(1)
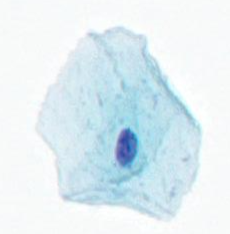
Cervical cytology, Papanicolaou stain.
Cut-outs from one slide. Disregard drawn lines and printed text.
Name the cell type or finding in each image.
Seen here: intermediate squamous cell(s) (category: normal cellular component).
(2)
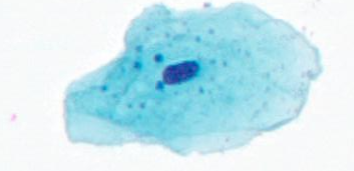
This shows intermediate squamous cell(s).
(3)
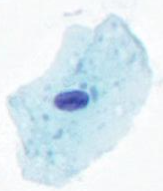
Intermediate squamous cell(s).
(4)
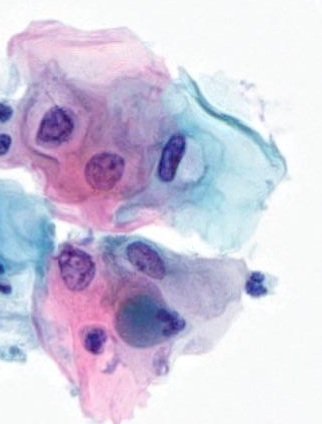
The finding here is low-grade squamous intraepithelial lesion (LSIL).
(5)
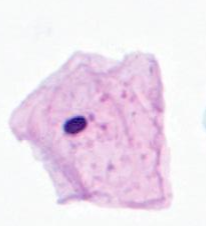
Interpretation: superficial squamous cell(s).